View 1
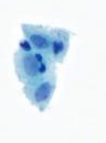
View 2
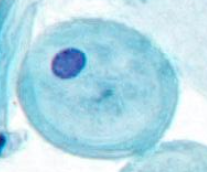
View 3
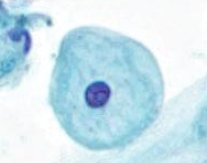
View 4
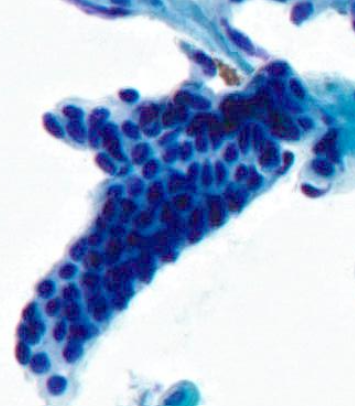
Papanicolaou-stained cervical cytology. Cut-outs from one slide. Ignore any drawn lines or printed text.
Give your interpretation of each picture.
View 1: squamous metaplasia
View 2: intermediate squamous cell(s)
View 3: intermediate squamous cell(s)
View 4: endocervical glandular cell(s)